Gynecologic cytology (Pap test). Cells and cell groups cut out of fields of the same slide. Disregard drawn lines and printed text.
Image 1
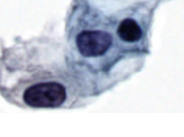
Read as LSIL.
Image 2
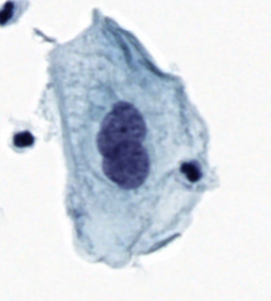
Seen here: ASC-US (category: epithelial cell abnormality, squamous).
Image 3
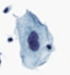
Interpretation: ASC-US.
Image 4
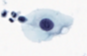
Read as ASC-US.